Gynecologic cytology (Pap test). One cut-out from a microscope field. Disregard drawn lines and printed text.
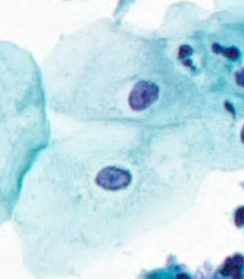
Finding: intermediate squamous cell(s)
Category: normal cellular component